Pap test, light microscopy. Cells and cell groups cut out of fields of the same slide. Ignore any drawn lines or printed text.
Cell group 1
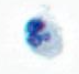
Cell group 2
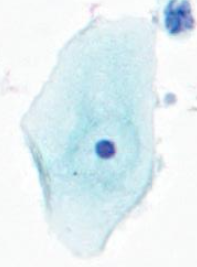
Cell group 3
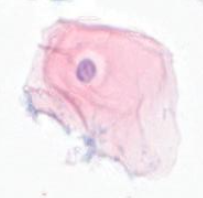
{"cell_group_1": "neutrophil(s)", "cell_group_2": "superficial squamous cell(s)", "cell_group_3": "superficial squamous cell(s)"}